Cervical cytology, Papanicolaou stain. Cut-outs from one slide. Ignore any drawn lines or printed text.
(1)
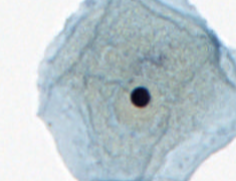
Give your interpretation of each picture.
Seen here: superficial squamous cell(s) (category: normal cellular component).
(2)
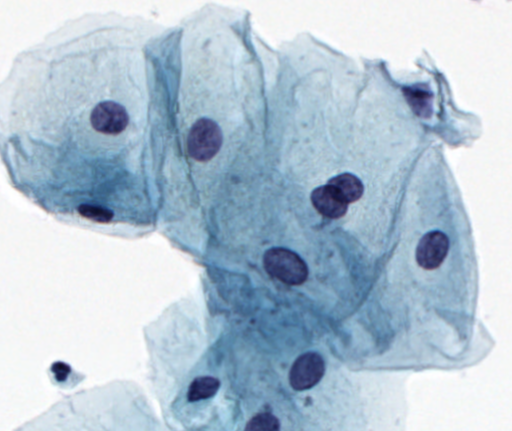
Seen here: intermediate squamous cell(s) (category: normal cellular component).
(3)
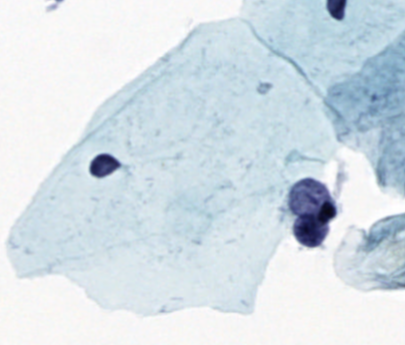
This shows superficial squamous cell(s).
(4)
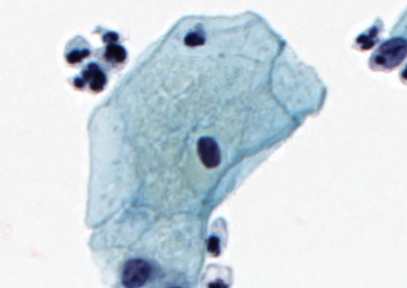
Superficial squamous cell(s).